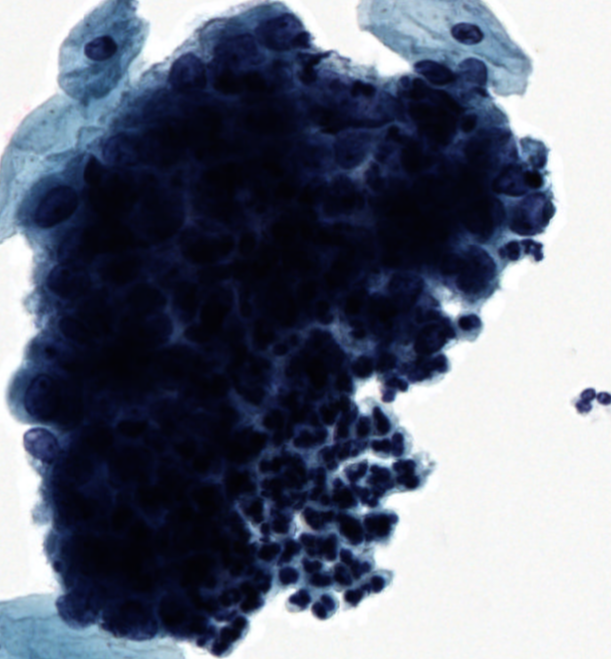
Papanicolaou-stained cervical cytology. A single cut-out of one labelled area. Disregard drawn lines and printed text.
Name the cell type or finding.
Atypical glandular cells, favor neoplastic.